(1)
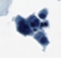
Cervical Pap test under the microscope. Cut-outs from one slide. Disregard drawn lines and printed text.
This shows endocervical cell(s).
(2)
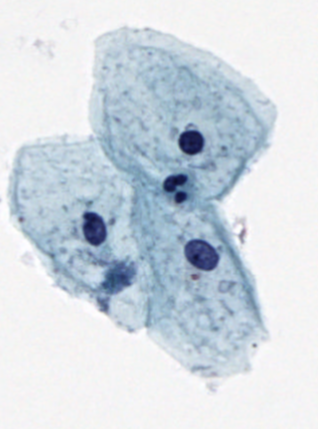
Superficial squamous cell(s). Category: normal cellular component.
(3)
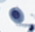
Parabasal cell(s).
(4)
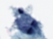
Seen here: endocervical cell(s) (category: normal cellular component).
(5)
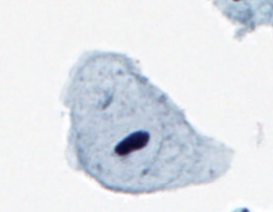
Superficial squamous cell(s).
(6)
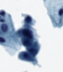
Seen here: parabasal cell(s) (category: normal cellular component).